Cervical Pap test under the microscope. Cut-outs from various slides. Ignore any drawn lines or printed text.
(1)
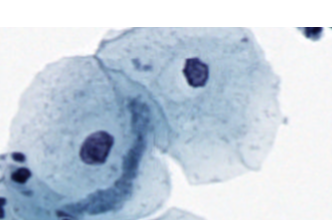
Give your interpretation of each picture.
Interpretation: intermediate squamous cell(s).
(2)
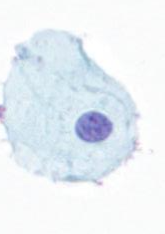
This shows intermediate squamous cell(s).
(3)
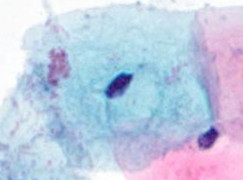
Interpretation: superficial squamous cell(s).
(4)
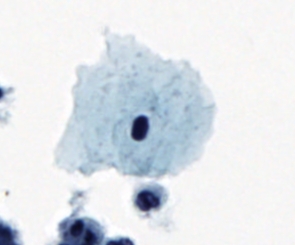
This shows superficial squamous cell(s).